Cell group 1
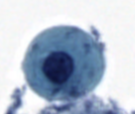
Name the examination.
Gynecologic cytology (Pap test).
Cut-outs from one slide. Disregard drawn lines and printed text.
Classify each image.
Seen here: parabasal cell(s) (category: normal cellular component).
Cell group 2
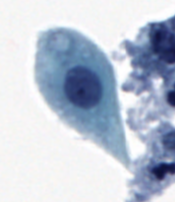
The finding here is squamous metaplasia.